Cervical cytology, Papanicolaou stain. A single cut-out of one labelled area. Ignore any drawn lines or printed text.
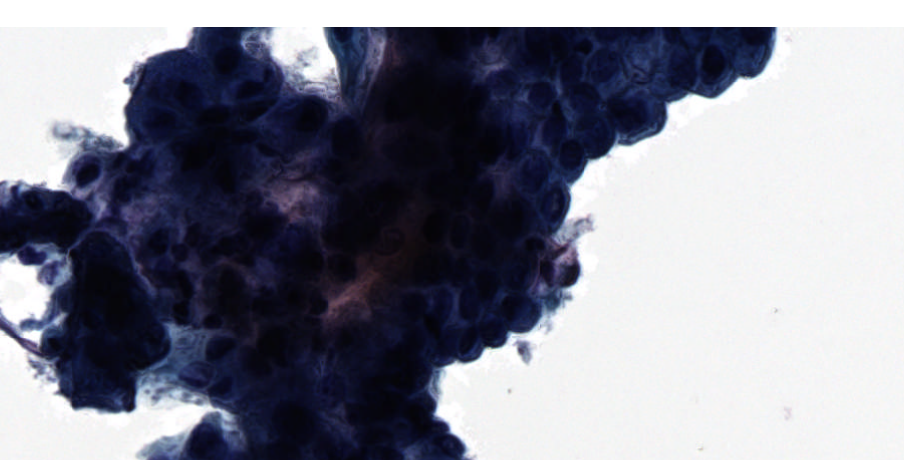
{"finding": "endocervical cell(s)", "category": "normal cellular component"}